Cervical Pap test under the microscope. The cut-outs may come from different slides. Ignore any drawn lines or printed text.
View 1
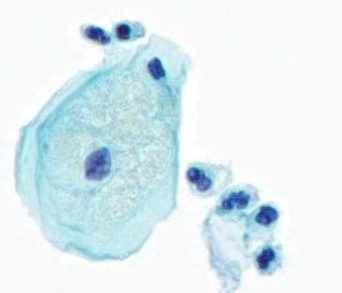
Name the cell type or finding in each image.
Read as intermediate squamous cell(s).
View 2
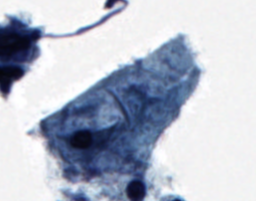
Read as intermediate squamous cell(s).
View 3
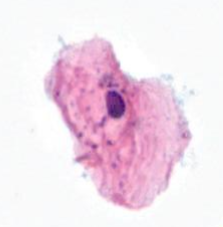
Superficial squamous cell(s).
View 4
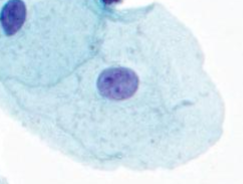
This shows intermediate squamous cell(s).